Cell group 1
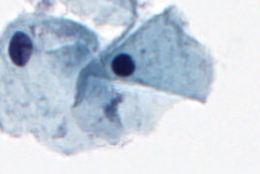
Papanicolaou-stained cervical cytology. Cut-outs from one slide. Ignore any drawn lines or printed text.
Seen here: intermediate squamous cell(s) (category: normal cellular component).
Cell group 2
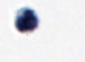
The finding here is neutrophil(s).
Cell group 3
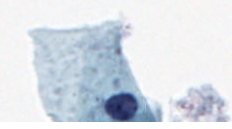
Seen here: intermediate squamous cell(s) (category: normal cellular component).
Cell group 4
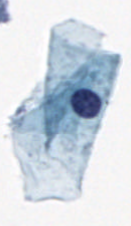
Interpretation: intermediate squamous cell(s).
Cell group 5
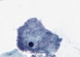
Gardnerella vaginalis. Category: organism.